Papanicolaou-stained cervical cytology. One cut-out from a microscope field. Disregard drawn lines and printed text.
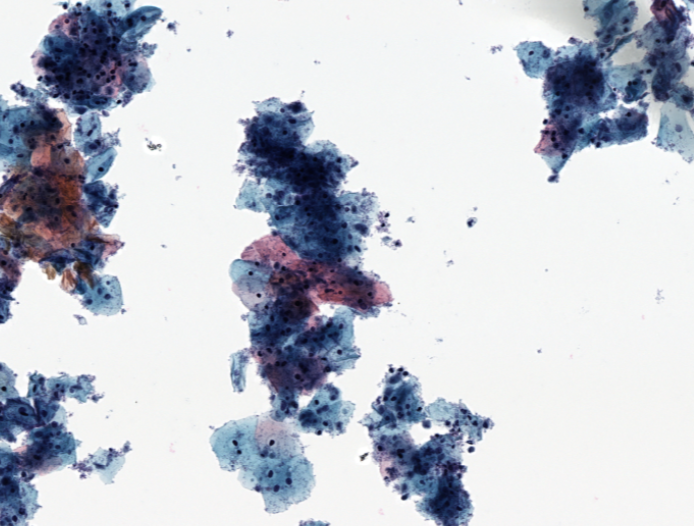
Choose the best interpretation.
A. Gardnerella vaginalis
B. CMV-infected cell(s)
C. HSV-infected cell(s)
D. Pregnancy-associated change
A. Gardnerella vaginalis